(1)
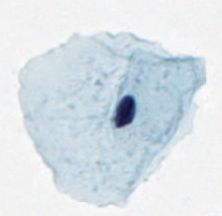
Pap test, light microscopy.
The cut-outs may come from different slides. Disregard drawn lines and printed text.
Seen here: superficial squamous cell(s) (category: normal cellular component).
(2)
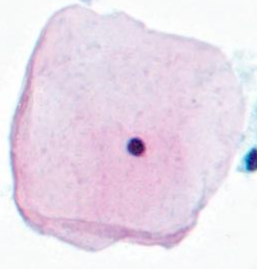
Read as superficial squamous cell(s).
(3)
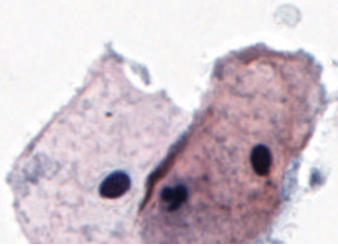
Seen here: superficial squamous cell(s) (category: normal cellular component).
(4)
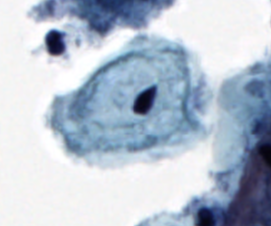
Read as superficial squamous cell(s).
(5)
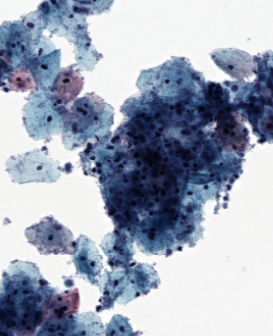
Gardnerella vaginalis (shift in flora suggestive of bacterial vaginosis).
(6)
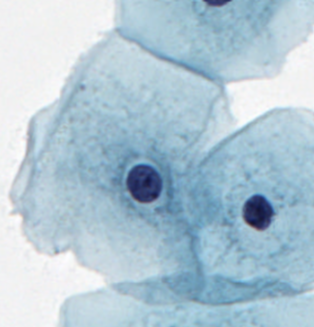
Intermediate squamous cell(s).
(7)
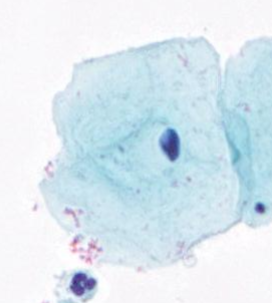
This shows superficial squamous cell(s).
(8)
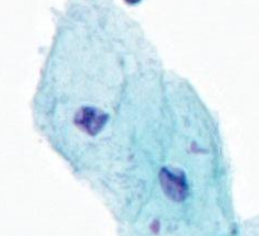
Read as Gardnerella vaginalis (shift in flora suggestive of bacterial vaginosis).